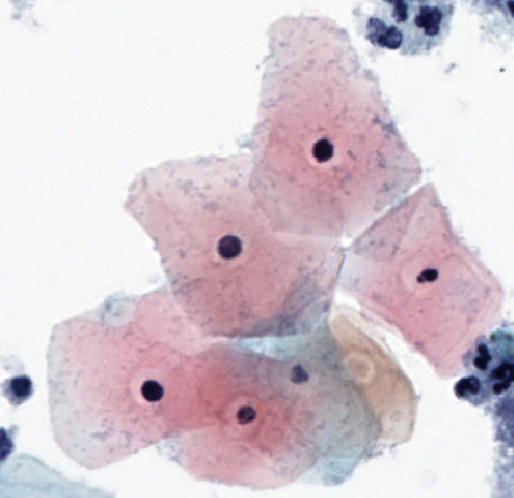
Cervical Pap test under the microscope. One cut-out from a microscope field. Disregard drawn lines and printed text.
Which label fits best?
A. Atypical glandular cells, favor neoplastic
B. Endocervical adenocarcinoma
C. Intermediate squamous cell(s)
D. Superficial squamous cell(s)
D. Superficial squamous cell(s)